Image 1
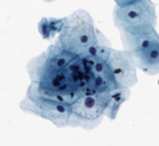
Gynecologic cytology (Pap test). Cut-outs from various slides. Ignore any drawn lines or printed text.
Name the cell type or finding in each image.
This shows intermediate squamous cell(s).
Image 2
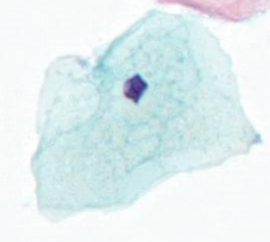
Superficial squamous cell(s). Category: normal cellular component.
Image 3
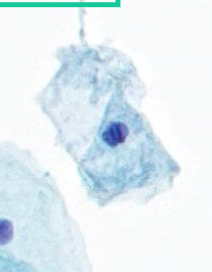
Intermediate squamous cell(s). Category: normal cellular component.
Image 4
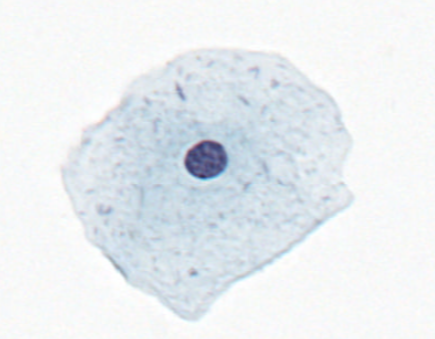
Interpretation: intermediate squamous cell(s).